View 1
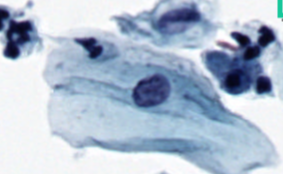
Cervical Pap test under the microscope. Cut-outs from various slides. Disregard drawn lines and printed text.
{"finding": "intermediate squamous cell(s)", "category": "normal cellular component"}
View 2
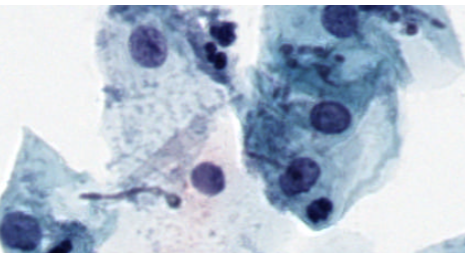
{"finding": "Candida spp.", "category": "organism"}
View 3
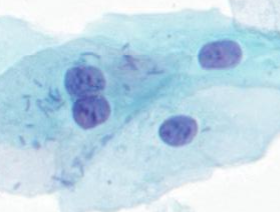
{"finding": "intermediate squamous cell(s)", "category": "normal cellular component"}
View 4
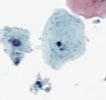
{"finding": "superficial squamous cell(s)", "category": "normal cellular component"}